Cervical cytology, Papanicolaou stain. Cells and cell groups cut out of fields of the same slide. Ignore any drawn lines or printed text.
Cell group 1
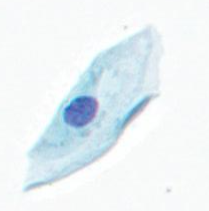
Finding: intermediate squamous cell(s)
Category: normal cellular component
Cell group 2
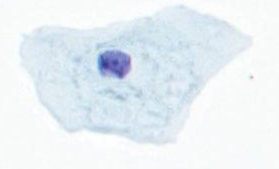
Finding: intermediate squamous cell(s)
Category: normal cellular component
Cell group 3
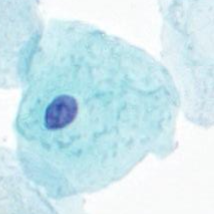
Finding: intermediate squamous cell(s)
Category: normal cellular component
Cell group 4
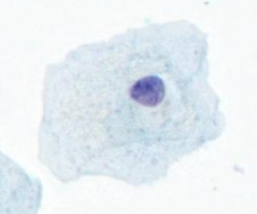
Finding: intermediate squamous cell(s)
Category: normal cellular component
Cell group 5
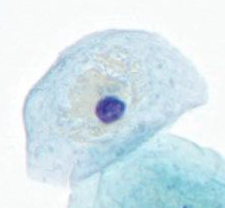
Finding: intermediate squamous cell(s)
Category: normal cellular component
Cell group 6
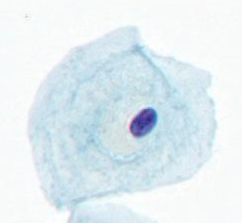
Finding: intermediate squamous cell(s)
Category: normal cellular component
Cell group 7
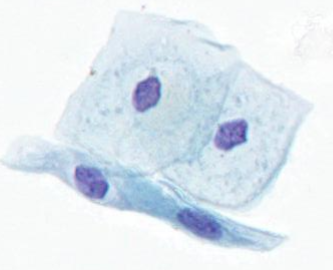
Finding: intermediate squamous cell(s)
Category: normal cellular component
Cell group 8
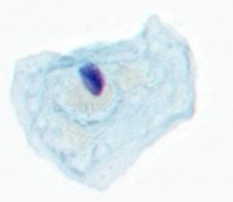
Finding: intermediate squamous cell(s)
Category: normal cellular component